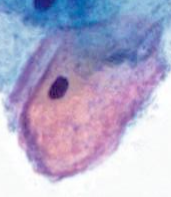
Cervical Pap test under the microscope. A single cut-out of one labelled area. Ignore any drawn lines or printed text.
Read as superficial squamous cell(s).